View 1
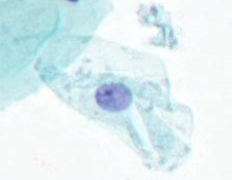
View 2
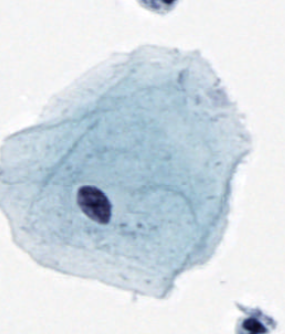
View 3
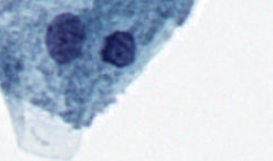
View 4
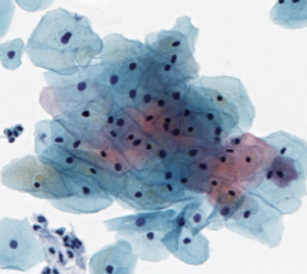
Papanicolaou-stained cervical cytology.
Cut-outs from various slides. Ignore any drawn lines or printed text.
View 1: intermediate squamous cell(s)
View 2: intermediate squamous cell(s)
View 3: intermediate squamous cell(s)
View 4: intermediate squamous cell(s)